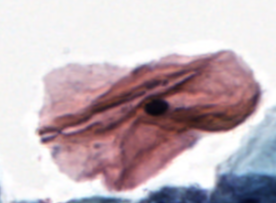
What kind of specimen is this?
Papanicolaou-stained cervical cytology.
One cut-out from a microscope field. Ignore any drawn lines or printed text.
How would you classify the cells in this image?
Superficial squamous cell(s). Category: normal cellular component.